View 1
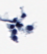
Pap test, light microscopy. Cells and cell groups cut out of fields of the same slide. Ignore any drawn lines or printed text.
Finding: polymorphonuclear neutrophil(s)
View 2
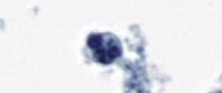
Finding: polymorphonuclear neutrophil(s)
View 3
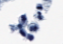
Finding: polymorphonuclear neutrophil(s)
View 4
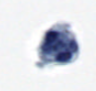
Finding: polymorphonuclear neutrophil(s)
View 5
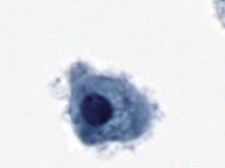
Finding: squamous metaplasia
Category: non-neoplastic finding